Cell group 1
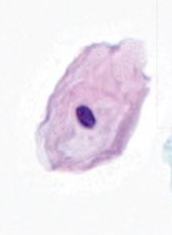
Papanicolaou-stained cervical cytology.
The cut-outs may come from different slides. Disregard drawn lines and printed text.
This shows superficial squamous cell(s).
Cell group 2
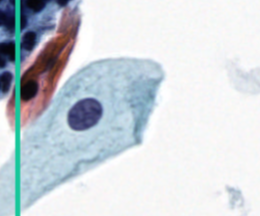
Intermediate squamous cell(s).
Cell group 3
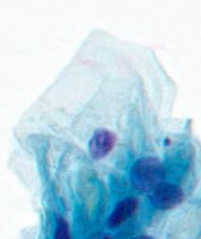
Interpretation: intermediate squamous cell(s).
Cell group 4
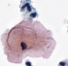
Interpretation: superficial squamous cell(s).
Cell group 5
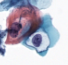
Read as low-grade squamous intraepithelial lesion (LSIL).
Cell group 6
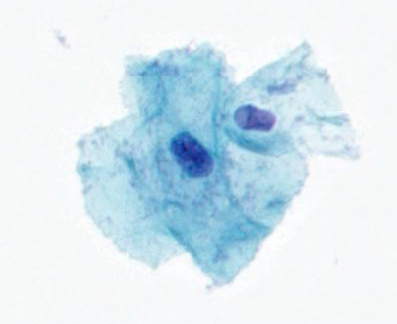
The finding here is intermediate squamous cell(s).